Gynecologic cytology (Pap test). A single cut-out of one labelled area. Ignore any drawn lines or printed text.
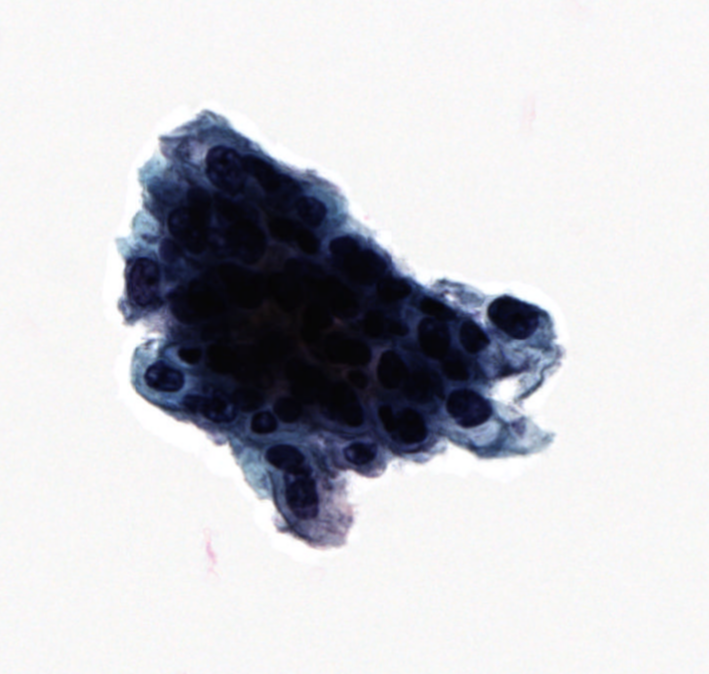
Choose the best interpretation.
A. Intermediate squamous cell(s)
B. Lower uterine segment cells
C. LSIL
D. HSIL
C. LSIL